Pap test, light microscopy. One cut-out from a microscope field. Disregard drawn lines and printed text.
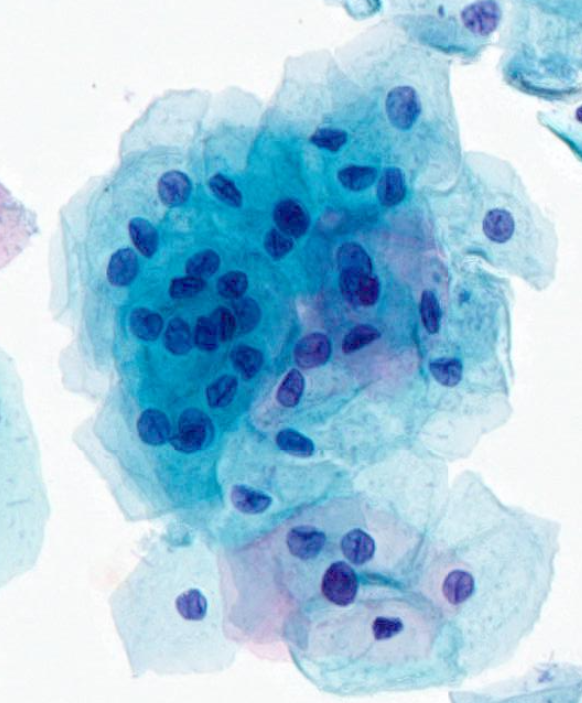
Finding: intermediate squamous cell(s)
Category: normal cellular component